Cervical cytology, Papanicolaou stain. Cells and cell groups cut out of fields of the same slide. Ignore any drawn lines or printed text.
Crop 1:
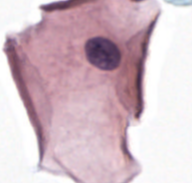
The finding here is superficial squamous cell(s).
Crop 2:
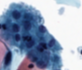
Neutrophil(s).
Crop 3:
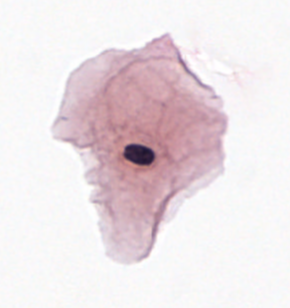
Seen here: superficial squamous cell(s) (category: normal cellular component).
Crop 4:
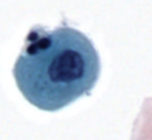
Interpretation: parabasal cell(s).
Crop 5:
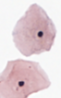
Seen here: superficial squamous cell(s) (category: normal cellular component).
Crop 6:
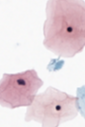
Read as superficial squamous cell(s).